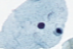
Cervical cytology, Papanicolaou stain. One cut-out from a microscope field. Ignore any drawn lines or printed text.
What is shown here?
Superficial squamous cell(s). Category: normal cellular component.